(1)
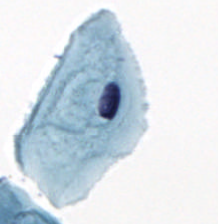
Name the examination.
Pap test, light microscopy.
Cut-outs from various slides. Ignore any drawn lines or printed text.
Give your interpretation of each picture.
Superficial squamous cell(s).
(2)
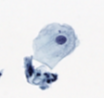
Intermediate squamous cell(s). Category: normal cellular component.
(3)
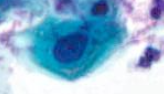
The finding here is squamous metaplasia.
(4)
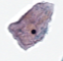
Superficial squamous cell(s). Category: normal cellular component.